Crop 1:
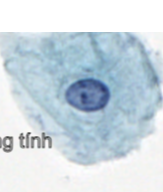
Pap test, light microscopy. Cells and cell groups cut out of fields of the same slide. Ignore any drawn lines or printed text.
This shows intermediate squamous cell(s).
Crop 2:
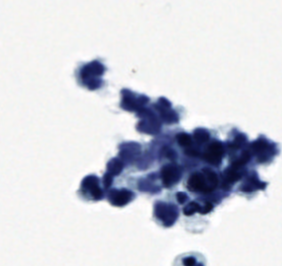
Polymorphonuclear neutrophil(s).
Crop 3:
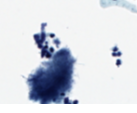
Seen here: Actinomyces spp. (category: organism).